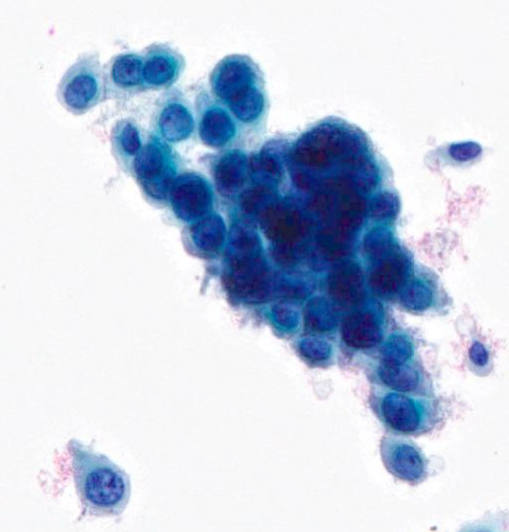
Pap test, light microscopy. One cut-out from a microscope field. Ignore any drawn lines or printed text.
Finding: high-grade squamous intraepithelial lesion (HSIL)
Category: epithelial cell abnormality, squamous